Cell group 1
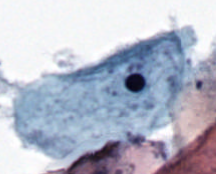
Papanicolaou-stained cervical cytology.
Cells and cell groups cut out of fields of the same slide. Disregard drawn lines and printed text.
Finding: superficial squamous cell(s)
Category: normal cellular component
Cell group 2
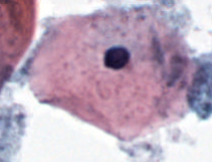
Finding: superficial squamous cell(s)
Category: normal cellular component